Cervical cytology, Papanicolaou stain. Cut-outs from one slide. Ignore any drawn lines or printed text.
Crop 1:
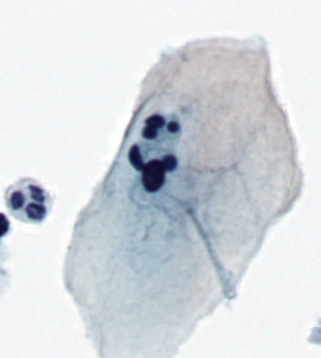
Read as superficial squamous cell(s).
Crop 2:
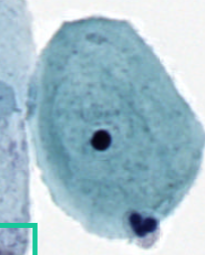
Superficial squamous cell(s). Category: normal cellular component.
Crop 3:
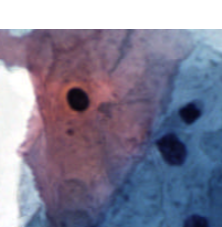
Read as superficial squamous cell(s).
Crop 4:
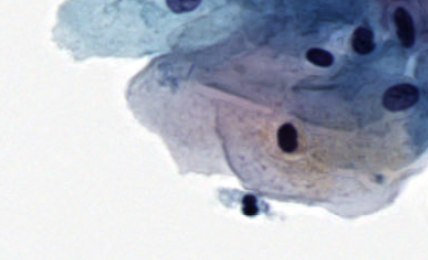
Seen here: superficial squamous cell(s) (category: normal cellular component).
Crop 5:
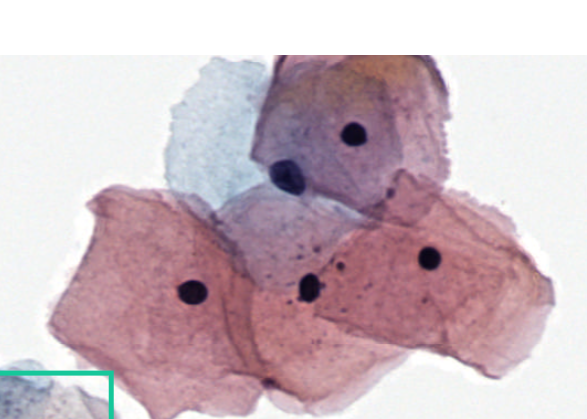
Interpretation: superficial squamous cell(s).
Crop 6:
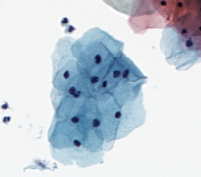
This shows intermediate squamous cell(s).